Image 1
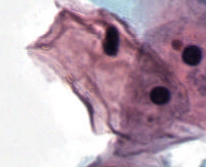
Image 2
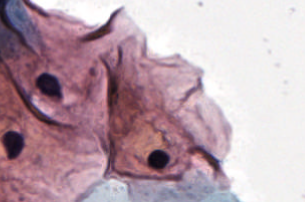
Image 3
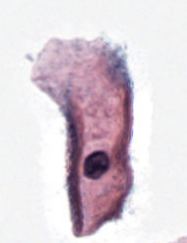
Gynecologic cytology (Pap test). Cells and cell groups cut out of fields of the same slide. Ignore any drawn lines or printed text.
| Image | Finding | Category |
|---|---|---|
| 1 | superficial squamous cell(s) | normal cellular component |
| 2 | superficial squamous cell(s) | normal cellular component |
| 3 | intermediate squamous cell(s) | normal cellular component |